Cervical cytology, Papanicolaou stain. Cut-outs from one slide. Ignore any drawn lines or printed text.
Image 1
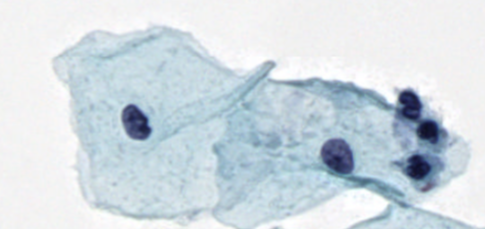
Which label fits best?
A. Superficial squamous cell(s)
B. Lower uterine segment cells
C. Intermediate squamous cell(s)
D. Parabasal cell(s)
C. Intermediate squamous cell(s)
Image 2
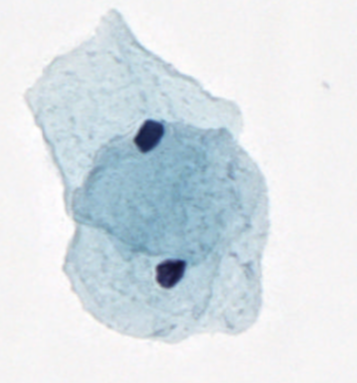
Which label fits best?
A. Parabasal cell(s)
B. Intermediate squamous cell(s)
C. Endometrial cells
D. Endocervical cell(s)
B. Intermediate squamous cell(s)
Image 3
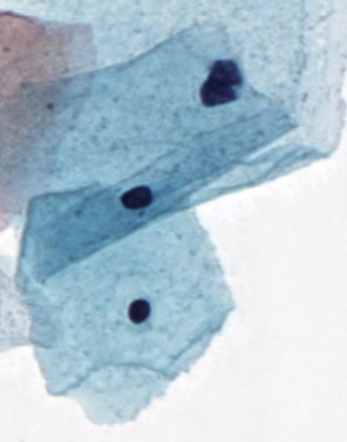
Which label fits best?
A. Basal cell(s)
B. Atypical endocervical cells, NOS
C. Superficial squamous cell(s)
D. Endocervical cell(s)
C. Superficial squamous cell(s)